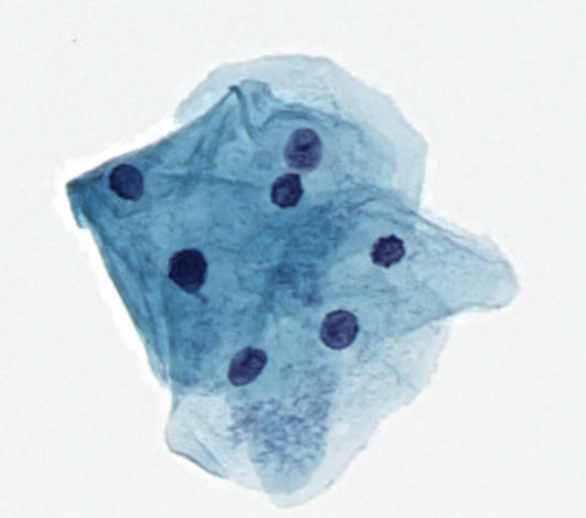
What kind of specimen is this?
Cervical cytology, Papanicolaou stain.
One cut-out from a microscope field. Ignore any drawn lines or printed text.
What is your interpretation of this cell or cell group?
Intermediate squamous cell(s). Category: normal cellular component.